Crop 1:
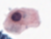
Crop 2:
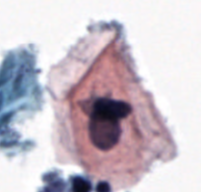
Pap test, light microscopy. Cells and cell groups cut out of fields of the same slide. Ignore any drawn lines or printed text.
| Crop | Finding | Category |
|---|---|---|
| 1 | keratotic change | non-neoplastic finding |
| 2 | keratotic change | non-neoplastic finding |